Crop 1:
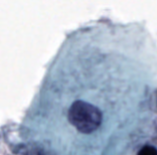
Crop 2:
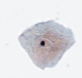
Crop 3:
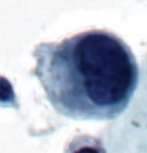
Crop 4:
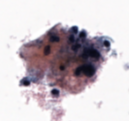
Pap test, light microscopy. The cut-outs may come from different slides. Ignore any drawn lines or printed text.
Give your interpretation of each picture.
Crop 1: intermediate squamous cell(s)
Crop 2: superficial squamous cell(s)
Crop 3: high-grade squamous intraepithelial lesion (HSIL)
Crop 4: Gardnerella vaginalis (shift in flora suggestive of bacterial vaginosis)